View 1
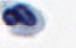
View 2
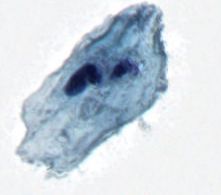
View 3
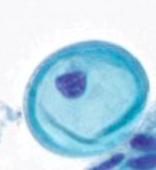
Cervical cytology, Papanicolaou stain.
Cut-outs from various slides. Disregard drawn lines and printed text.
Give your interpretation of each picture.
View 1: polymorphonuclear neutrophil(s)
View 2: superficial squamous cell(s)
View 3: squamous metaplasia